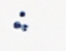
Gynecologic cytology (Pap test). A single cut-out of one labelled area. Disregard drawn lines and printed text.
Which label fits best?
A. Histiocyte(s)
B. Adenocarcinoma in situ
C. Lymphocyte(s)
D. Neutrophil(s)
D. Neutrophil(s)